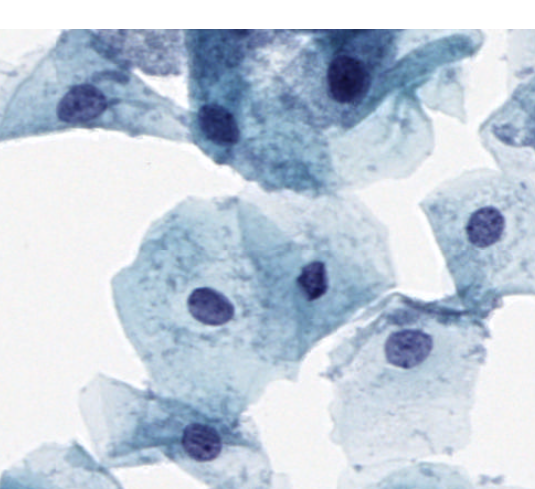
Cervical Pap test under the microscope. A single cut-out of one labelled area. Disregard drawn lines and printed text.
{"finding": "intermediate squamous cell(s)", "category": "normal cellular component"}